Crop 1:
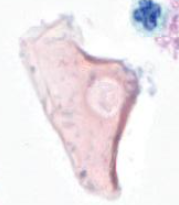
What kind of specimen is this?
Gynecologic cytology (Pap test).
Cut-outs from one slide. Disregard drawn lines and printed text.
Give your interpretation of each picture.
This shows superficial squamous cell(s).
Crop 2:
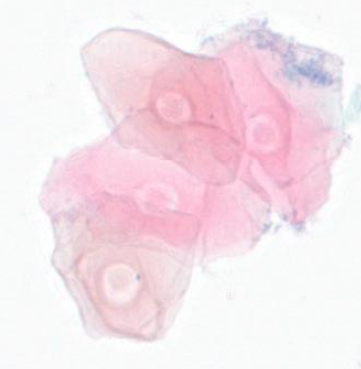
Superficial squamous cell(s).
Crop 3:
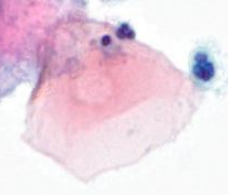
Seen here: superficial squamous cell(s) (category: normal cellular component).
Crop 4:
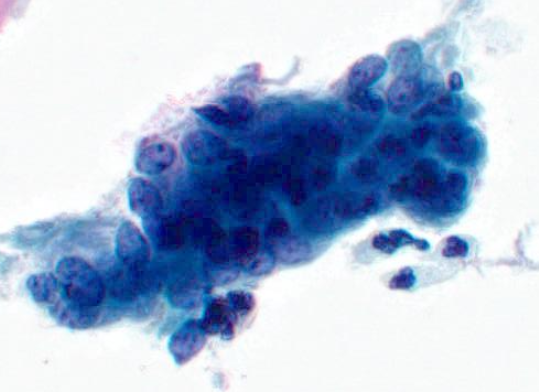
This shows endometrial cells.
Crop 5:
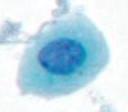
Parabasal cell(s).